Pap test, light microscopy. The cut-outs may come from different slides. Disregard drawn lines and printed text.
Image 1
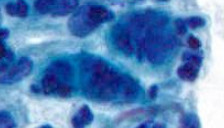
HSV-infected cell(s). Category: organism.
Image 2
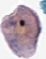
Seen here: superficial squamous cell(s) (category: normal cellular component).
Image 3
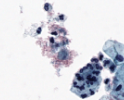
This shows Trichomonas vaginalis.
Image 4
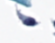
The finding here is endocervical glandular cell(s).
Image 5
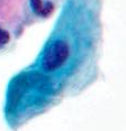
Interpretation: intermediate squamous cell(s).
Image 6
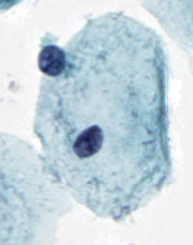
The finding here is intermediate squamous cell(s).